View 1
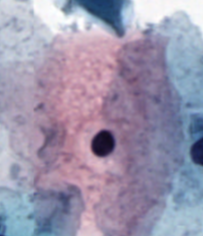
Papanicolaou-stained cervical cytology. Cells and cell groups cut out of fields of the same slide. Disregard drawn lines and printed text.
Read as superficial squamous cell(s).
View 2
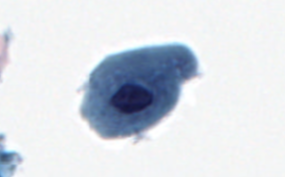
Read as atypical squamous cells of undetermined significance (ASC-US).
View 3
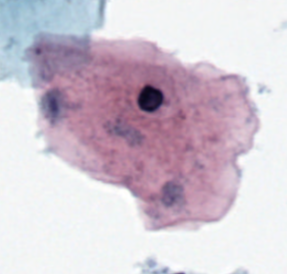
Seen here: superficial squamous cell(s) (category: normal cellular component).
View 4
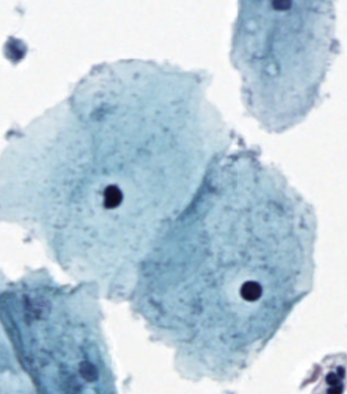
Seen here: superficial squamous cell(s) (category: normal cellular component).
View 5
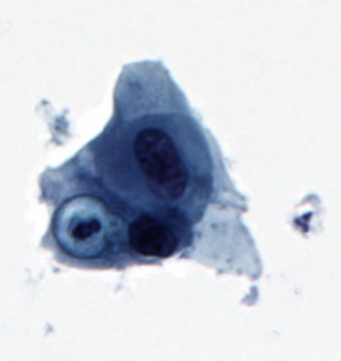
The finding here is low-grade squamous intraepithelial lesion (LSIL).